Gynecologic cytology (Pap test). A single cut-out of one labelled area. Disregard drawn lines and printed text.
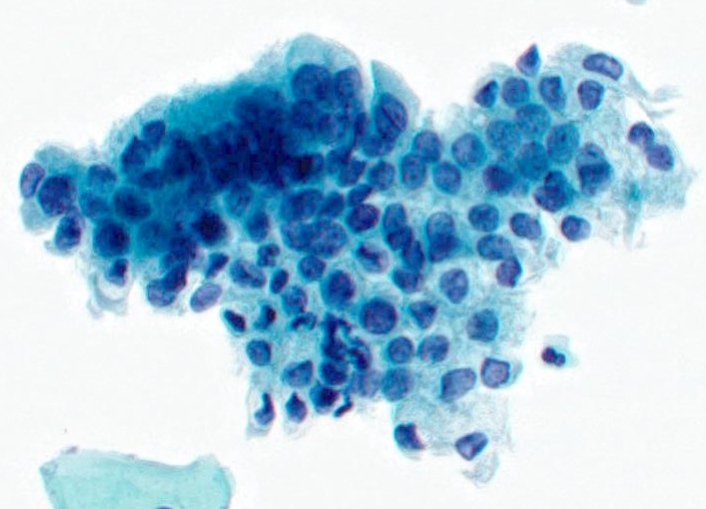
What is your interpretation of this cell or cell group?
Read as endocervical cell(s).